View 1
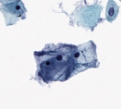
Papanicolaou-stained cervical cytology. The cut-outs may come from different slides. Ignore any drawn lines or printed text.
Finding: Gardnerella vaginalis
Category: organism
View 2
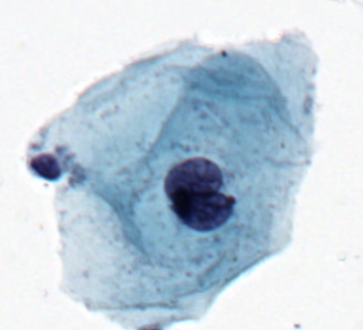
Finding: atypical squamous cells of undetermined significance (ASC-US)
Category: epithelial cell abnormality, squamous
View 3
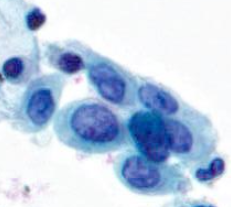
Finding: atypical squamous cells, cannot exclude HSIL (ASC-H)
Category: epithelial cell abnormality, squamous